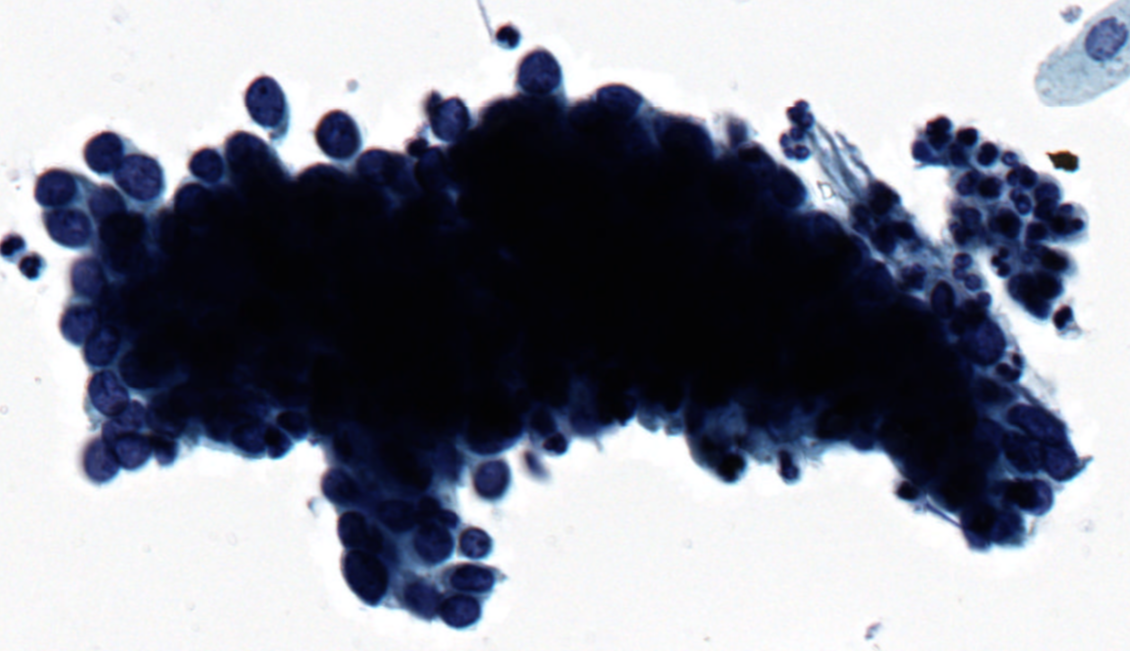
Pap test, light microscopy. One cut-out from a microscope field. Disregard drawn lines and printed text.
Interpretation: endocervical adenocarcinoma.